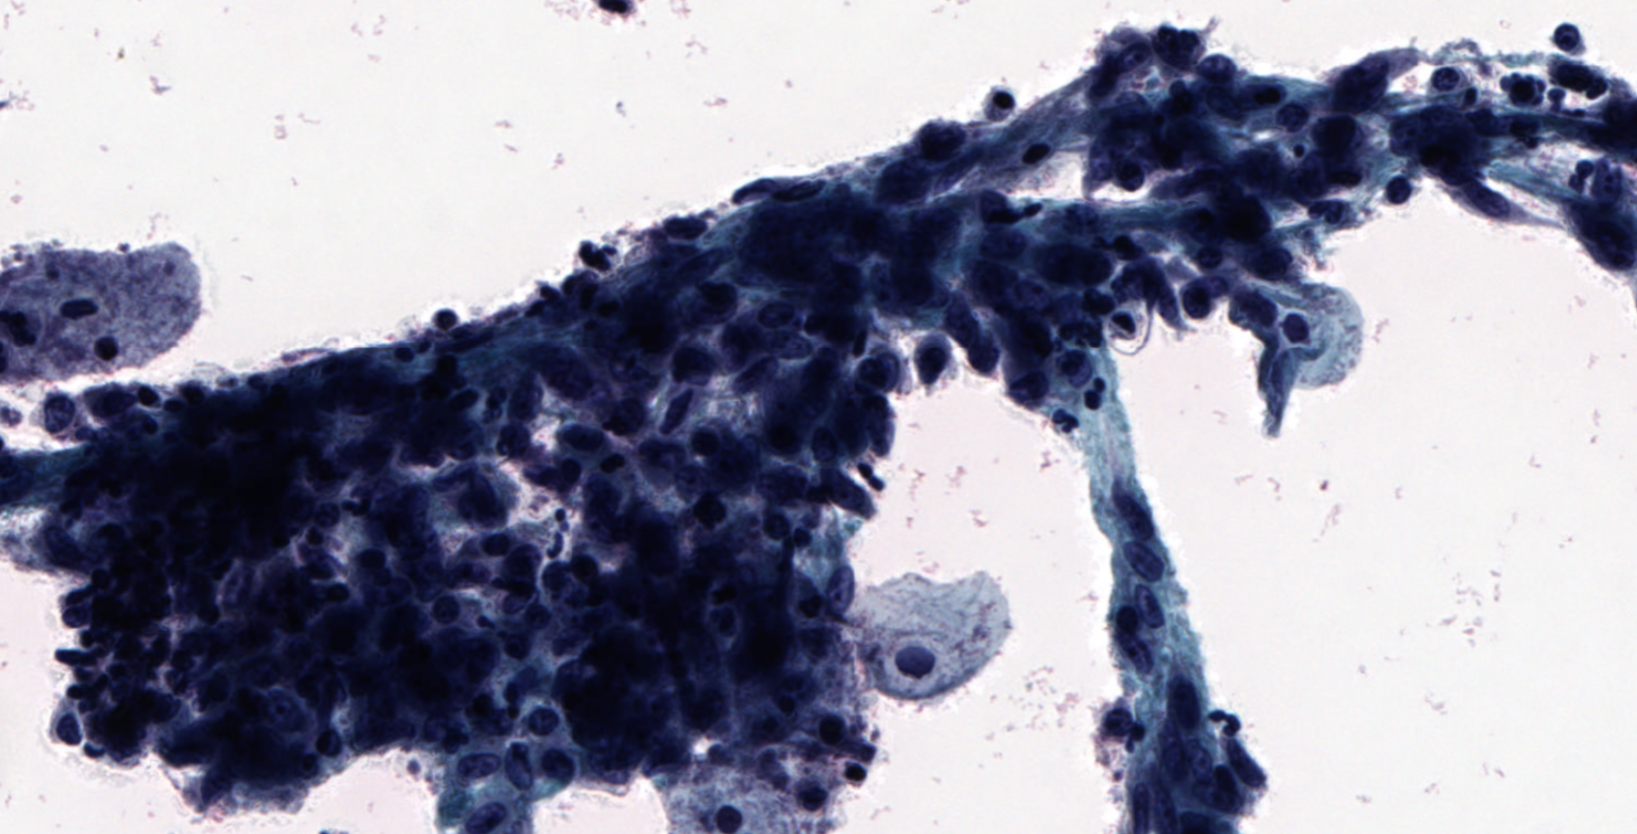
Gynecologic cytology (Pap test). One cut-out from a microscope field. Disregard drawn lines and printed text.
Squamous cell(s) with repair. Category: non-neoplastic finding.